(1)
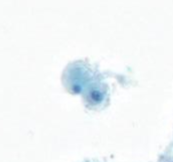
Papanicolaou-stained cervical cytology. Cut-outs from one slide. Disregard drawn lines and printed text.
Seen here: Trichomonas vaginalis (category: organism).
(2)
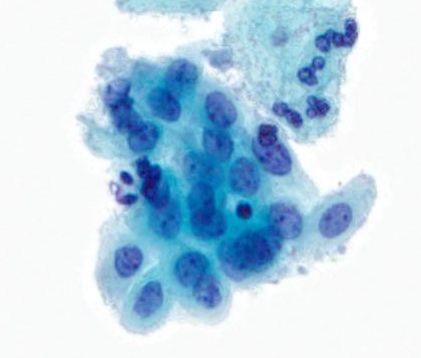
Squamous metaplasia.
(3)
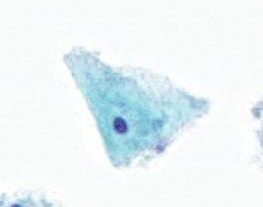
This shows superficial squamous cell(s).
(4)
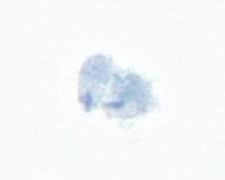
Read as Trichomonas vaginalis.
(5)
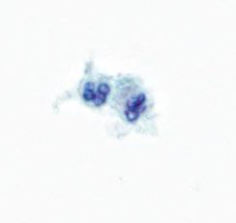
The finding here is polymorphonuclear neutrophil(s).